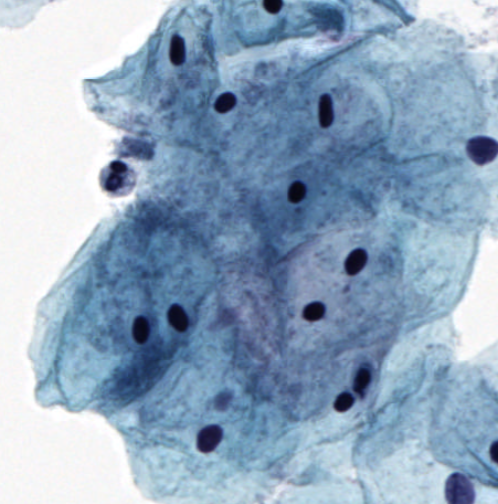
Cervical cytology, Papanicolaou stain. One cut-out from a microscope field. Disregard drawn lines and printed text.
Read as Gardnerella vaginalis (shift in flora suggestive of bacterial vaginosis).